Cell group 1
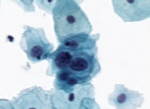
Papanicolaou-stained cervical cytology.
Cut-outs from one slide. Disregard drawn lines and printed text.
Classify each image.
Seen here: low-grade squamous intraepithelial lesion (LSIL) (category: epithelial cell abnormality, squamous).
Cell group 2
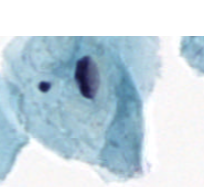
The finding here is intermediate squamous cell(s).
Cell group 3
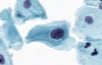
The finding here is ASC-US.
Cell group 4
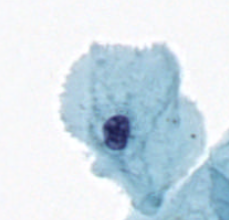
This shows intermediate squamous cell(s).
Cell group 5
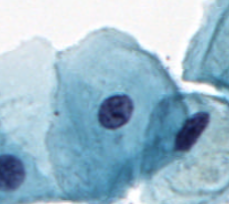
The finding here is intermediate squamous cell(s).